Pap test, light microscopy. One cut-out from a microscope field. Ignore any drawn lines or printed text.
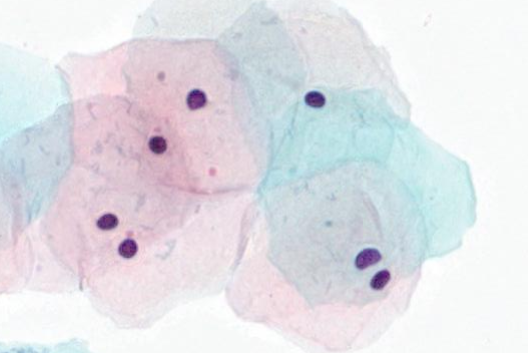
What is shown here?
Read as superficial squamous cell(s).